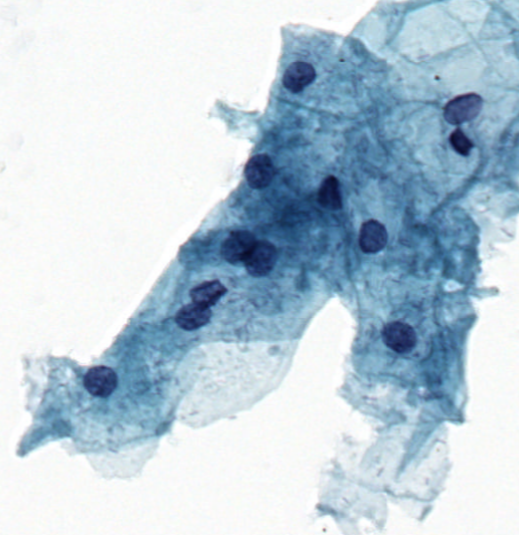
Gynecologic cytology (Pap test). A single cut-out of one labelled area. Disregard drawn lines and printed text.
{"finding": "Gardnerella vaginalis", "category": "organism"}